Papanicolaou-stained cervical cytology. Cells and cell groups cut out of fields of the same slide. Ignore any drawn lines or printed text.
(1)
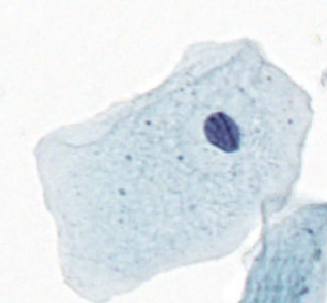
The finding here is superficial squamous cell(s).
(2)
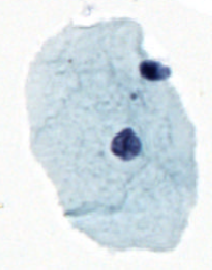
This shows intermediate squamous cell(s).
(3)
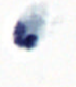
The finding here is polymorphonuclear neutrophil(s).